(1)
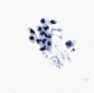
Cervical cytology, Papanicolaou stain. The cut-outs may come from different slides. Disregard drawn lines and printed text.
The finding here is neutrophil(s).
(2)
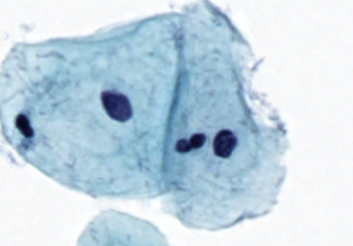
Seen here: intermediate squamous cell(s) (category: normal cellular component).
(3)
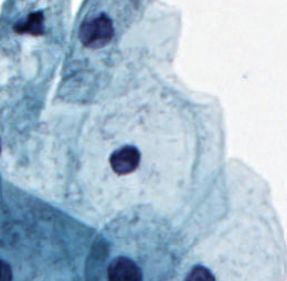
Read as intermediate squamous cell(s).
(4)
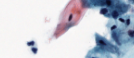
Seen here: superficial squamous cell(s) (category: normal cellular component).
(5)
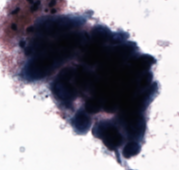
Cell(s) infected with herpes simplex virus (HSV). Category: organism.